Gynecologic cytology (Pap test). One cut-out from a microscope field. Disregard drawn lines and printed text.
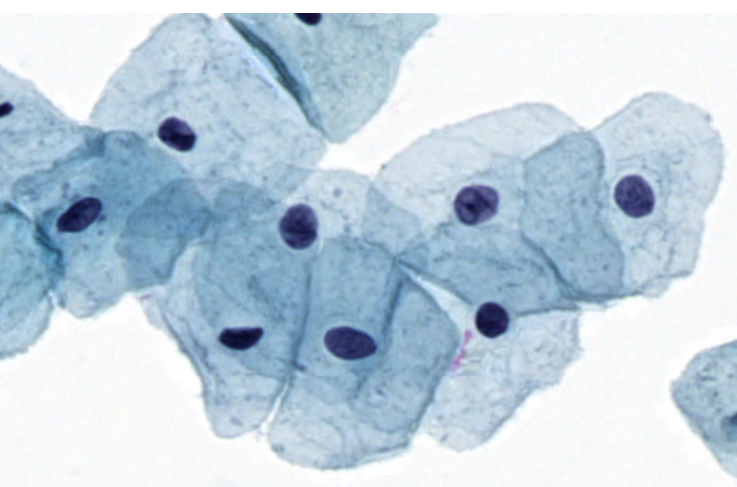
Finding: intermediate squamous cell(s)
Category: normal cellular component